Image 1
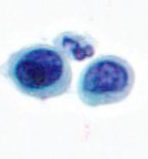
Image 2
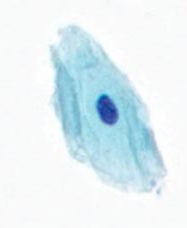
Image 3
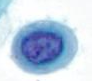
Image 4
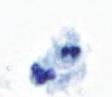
Gynecologic cytology (Pap test).
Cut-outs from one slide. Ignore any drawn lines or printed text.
Image 1: high-grade squamous intraepithelial lesion (HSIL)
Image 2: intermediate squamous cell(s)
Image 3: atypical squamous cells, cannot exclude HSIL (ASC-H)
Image 4: neutrophil(s)